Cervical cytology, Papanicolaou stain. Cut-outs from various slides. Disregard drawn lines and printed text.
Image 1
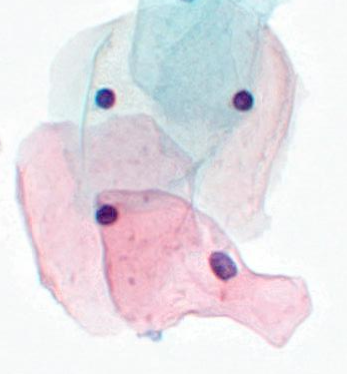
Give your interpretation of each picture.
This shows superficial squamous cell(s).
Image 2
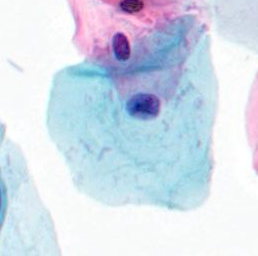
Interpretation: intermediate squamous cell(s).
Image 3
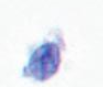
Read as lymphocyte(s).
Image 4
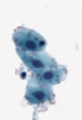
Read as parabasal cell(s).
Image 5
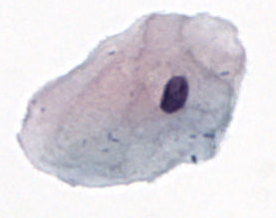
Seen here: intermediate squamous cell(s) (category: normal cellular component).
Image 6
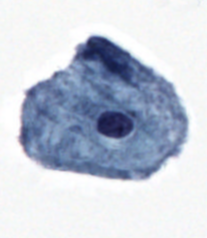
Intermediate squamous cell(s).
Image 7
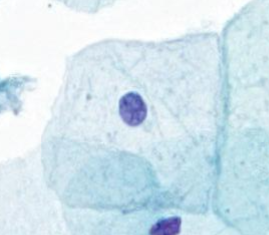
Intermediate squamous cell(s).
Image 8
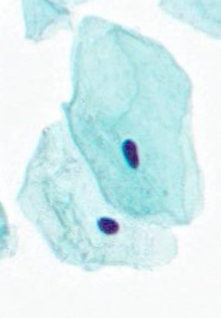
Interpretation: superficial squamous cell(s).